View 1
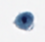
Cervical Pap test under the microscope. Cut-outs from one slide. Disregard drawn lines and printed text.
Finding: squamous metaplasia
Category: non-neoplastic finding
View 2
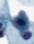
Finding: squamous metaplasia
Category: non-neoplastic finding
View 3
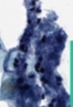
Finding: Gardnerella vaginalis (shift in flora suggestive of bacterial vaginosis)
Category: organism